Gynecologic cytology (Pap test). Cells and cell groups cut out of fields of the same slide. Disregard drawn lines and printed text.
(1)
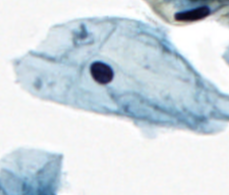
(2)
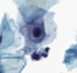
Image 1: superficial squamous cell(s)
Image 2: ASC-US